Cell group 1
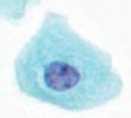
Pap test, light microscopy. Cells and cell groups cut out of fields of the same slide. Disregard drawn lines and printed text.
Interpretation: intermediate squamous cell(s).
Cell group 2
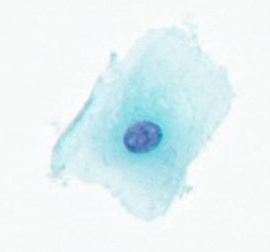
Intermediate squamous cell(s).
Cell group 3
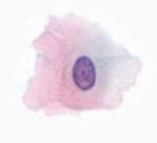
Keratotic change.